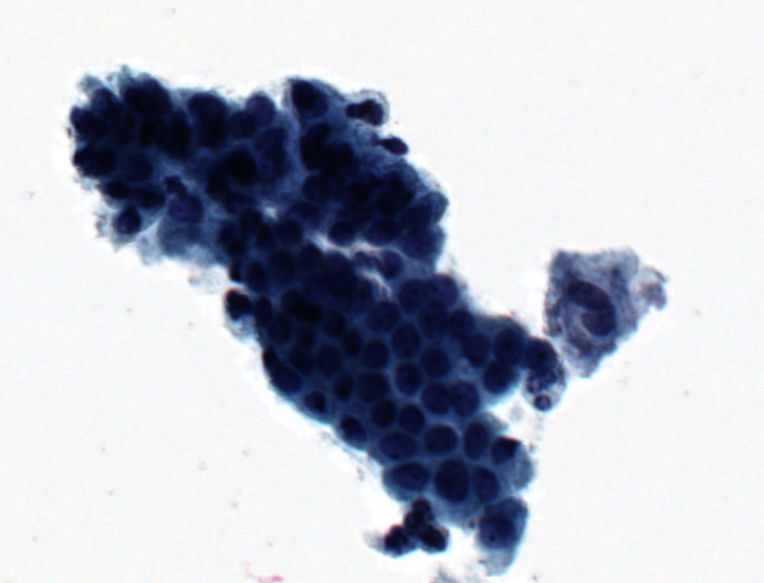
Pap test, light microscopy.
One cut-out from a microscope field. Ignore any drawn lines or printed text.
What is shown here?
Seen here: endocervical cell(s) (category: normal cellular component).